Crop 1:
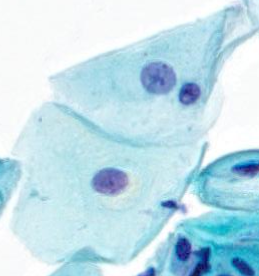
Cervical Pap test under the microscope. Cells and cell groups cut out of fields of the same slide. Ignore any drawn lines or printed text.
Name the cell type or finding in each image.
Read as intermediate squamous cell(s).
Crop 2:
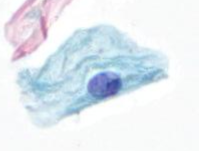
Interpretation: intermediate squamous cell(s).
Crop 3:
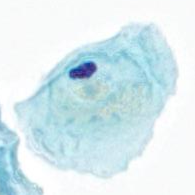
Intermediate squamous cell(s).
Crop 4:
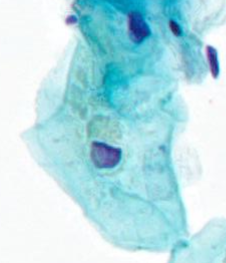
Intermediate squamous cell(s).
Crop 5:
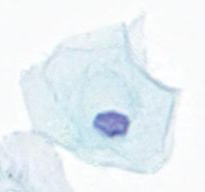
The finding here is intermediate squamous cell(s).
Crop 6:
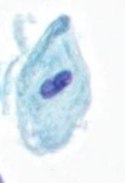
Seen here: intermediate squamous cell(s) (category: normal cellular component).